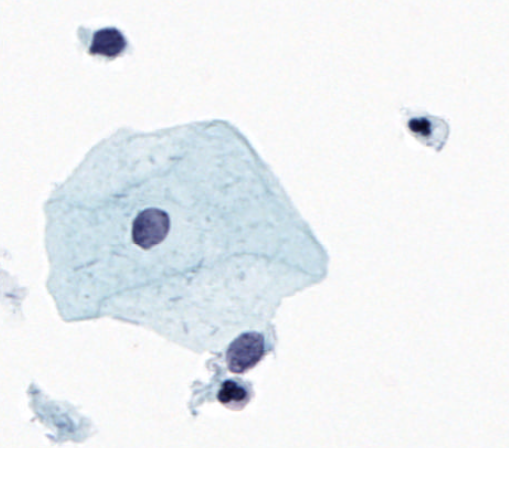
Cervical cytology, Papanicolaou stain.
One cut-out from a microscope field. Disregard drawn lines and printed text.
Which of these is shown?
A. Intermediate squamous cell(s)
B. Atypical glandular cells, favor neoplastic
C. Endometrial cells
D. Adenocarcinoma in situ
A. Intermediate squamous cell(s)